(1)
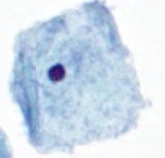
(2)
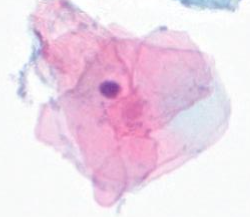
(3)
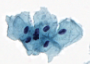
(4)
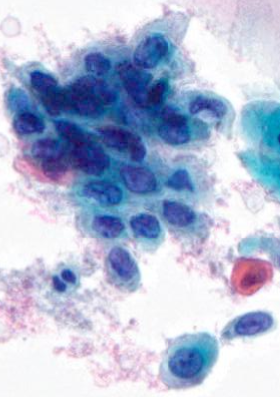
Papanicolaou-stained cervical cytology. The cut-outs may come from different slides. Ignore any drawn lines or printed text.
Image 1: Gardnerella vaginalis (shift in flora suggestive of bacterial vaginosis)
Image 2: superficial squamous cell(s)
Image 3: intermediate squamous cell(s)
Image 4: high-grade squamous intraepithelial lesion (HSIL)